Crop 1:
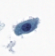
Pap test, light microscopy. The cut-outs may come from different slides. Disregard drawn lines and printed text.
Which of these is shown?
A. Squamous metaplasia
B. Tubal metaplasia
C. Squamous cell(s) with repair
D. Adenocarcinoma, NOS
A. Squamous metaplasia
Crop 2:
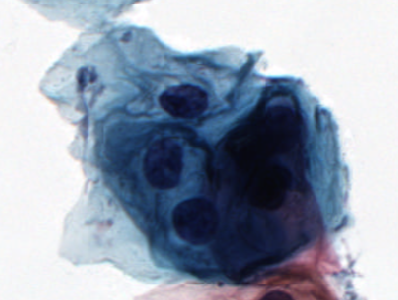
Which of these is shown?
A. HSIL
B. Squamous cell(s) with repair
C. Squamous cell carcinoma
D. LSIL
D. LSIL
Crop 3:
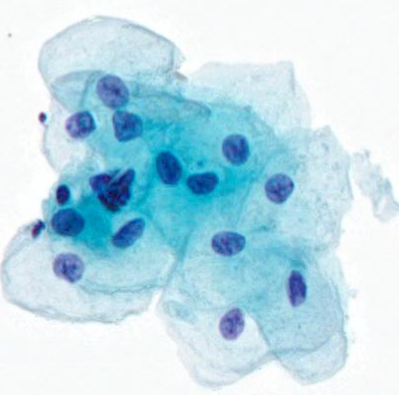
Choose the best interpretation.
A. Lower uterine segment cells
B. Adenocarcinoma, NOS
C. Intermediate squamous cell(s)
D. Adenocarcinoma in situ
C. Intermediate squamous cell(s)